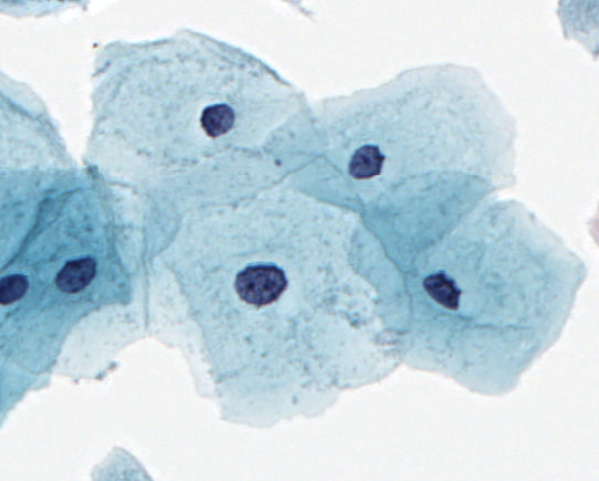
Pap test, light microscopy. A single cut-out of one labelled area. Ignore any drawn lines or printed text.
Seen here: intermediate squamous cell(s) (category: normal cellular component).